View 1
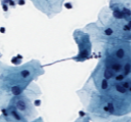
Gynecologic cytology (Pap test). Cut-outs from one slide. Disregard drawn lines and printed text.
{"finding": "Candida spp.", "category": "organism"}
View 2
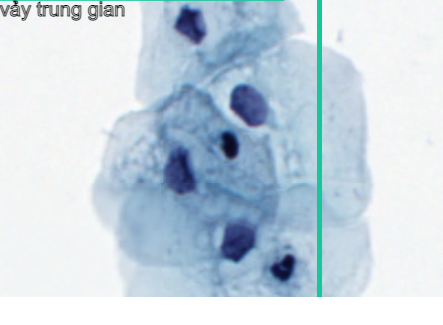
{"finding": "intermediate squamous cell(s)", "category": "normal cellular component"}
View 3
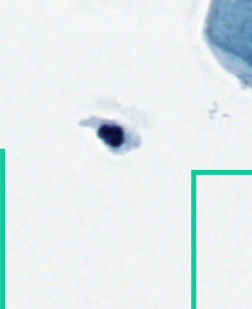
{"finding": "neutrophil(s)"}
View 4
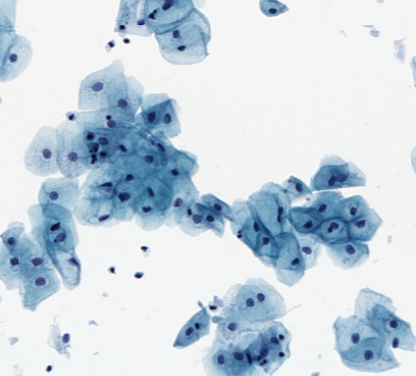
{"finding": "intermediate squamous cell(s)", "category": "normal cellular component"}
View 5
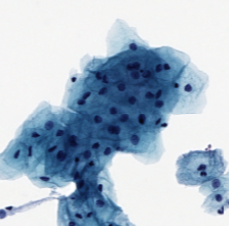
{"finding": "ASC-US", "category": "epithelial cell abnormality, squamous"}
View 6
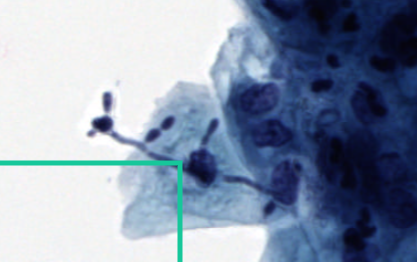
{"finding": "Candida spp.", "category": "organism"}